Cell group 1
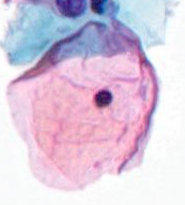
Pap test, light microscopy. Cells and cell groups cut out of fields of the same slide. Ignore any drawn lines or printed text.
This shows superficial squamous cell(s).
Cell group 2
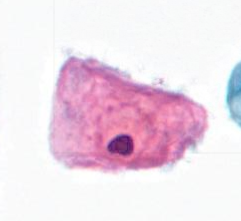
Superficial squamous cell(s).